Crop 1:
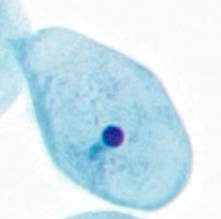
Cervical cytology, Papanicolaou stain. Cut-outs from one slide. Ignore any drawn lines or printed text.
This shows superficial squamous cell(s).
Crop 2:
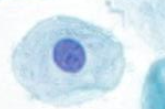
Intermediate squamous cell(s).
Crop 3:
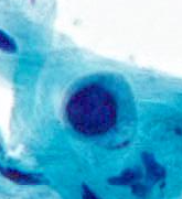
Read as high-grade squamous intraepithelial lesion (HSIL).